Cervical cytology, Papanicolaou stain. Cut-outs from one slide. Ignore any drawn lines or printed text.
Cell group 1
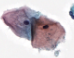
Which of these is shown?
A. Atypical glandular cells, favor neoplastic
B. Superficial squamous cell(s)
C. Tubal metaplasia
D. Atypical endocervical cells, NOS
B. Superficial squamous cell(s)
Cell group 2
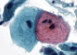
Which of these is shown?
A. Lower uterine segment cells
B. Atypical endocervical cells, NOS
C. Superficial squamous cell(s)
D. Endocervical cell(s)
C. Superficial squamous cell(s)
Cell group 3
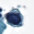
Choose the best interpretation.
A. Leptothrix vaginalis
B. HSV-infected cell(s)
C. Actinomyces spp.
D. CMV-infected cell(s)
B. HSV-infected cell(s)